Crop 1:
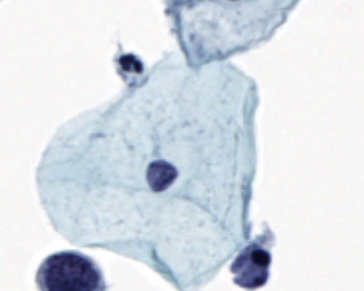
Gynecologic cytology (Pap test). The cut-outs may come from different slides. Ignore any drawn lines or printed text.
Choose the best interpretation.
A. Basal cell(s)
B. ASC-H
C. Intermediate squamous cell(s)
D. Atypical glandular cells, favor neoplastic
C. Intermediate squamous cell(s)
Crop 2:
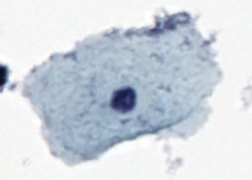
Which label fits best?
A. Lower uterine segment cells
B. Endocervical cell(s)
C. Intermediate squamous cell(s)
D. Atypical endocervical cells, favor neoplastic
C. Intermediate squamous cell(s)
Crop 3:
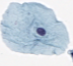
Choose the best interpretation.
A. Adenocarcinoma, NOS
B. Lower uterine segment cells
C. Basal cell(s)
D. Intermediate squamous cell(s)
D. Intermediate squamous cell(s)